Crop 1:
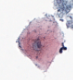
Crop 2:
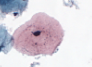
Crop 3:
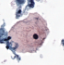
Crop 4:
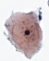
Cervical cytology, Papanicolaou stain.
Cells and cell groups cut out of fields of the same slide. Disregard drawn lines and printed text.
Crop 1: superficial squamous cell(s)
Crop 2: superficial squamous cell(s)
Crop 3: superficial squamous cell(s)
Crop 4: superficial squamous cell(s)